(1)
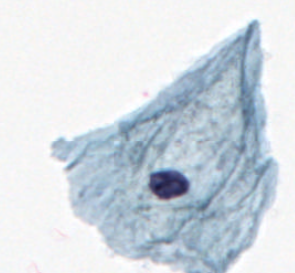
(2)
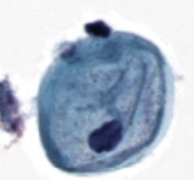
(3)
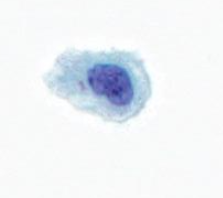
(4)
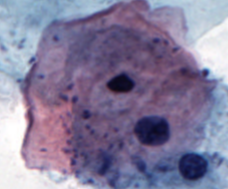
Papanicolaou-stained cervical cytology.
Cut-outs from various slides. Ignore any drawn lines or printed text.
Image 1: intermediate squamous cell(s)
Image 2: ASC-US
Image 3: LSIL
Image 4: superficial squamous cell(s)